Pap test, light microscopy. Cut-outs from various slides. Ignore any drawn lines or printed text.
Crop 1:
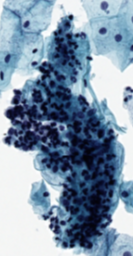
{"finding": "neutrophil(s)"}
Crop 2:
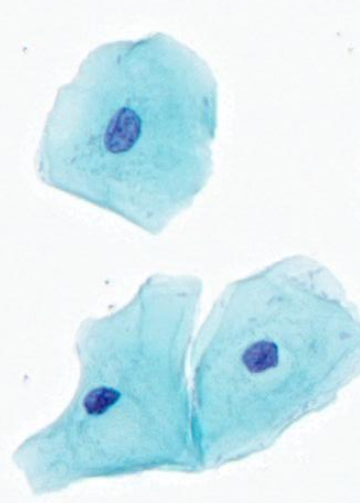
{"finding": "intermediate squamous cell(s)", "category": "normal cellular component"}